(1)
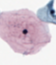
Gynecologic cytology (Pap test).
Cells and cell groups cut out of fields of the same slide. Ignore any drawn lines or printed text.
{"finding": "superficial squamous cell(s)", "category": "normal cellular component"}
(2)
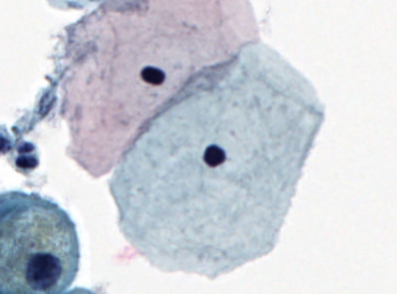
{"finding": "superficial squamous cell(s)", "category": "normal cellular component"}